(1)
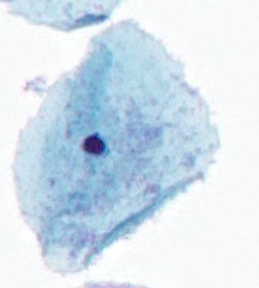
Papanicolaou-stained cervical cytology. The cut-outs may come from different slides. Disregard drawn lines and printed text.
The finding here is Gardnerella vaginalis.
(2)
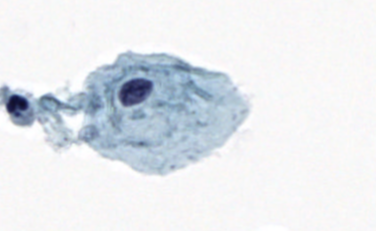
This shows intermediate squamous cell(s).
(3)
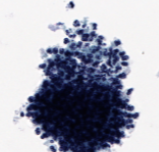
Interpretation: neutrophil(s).